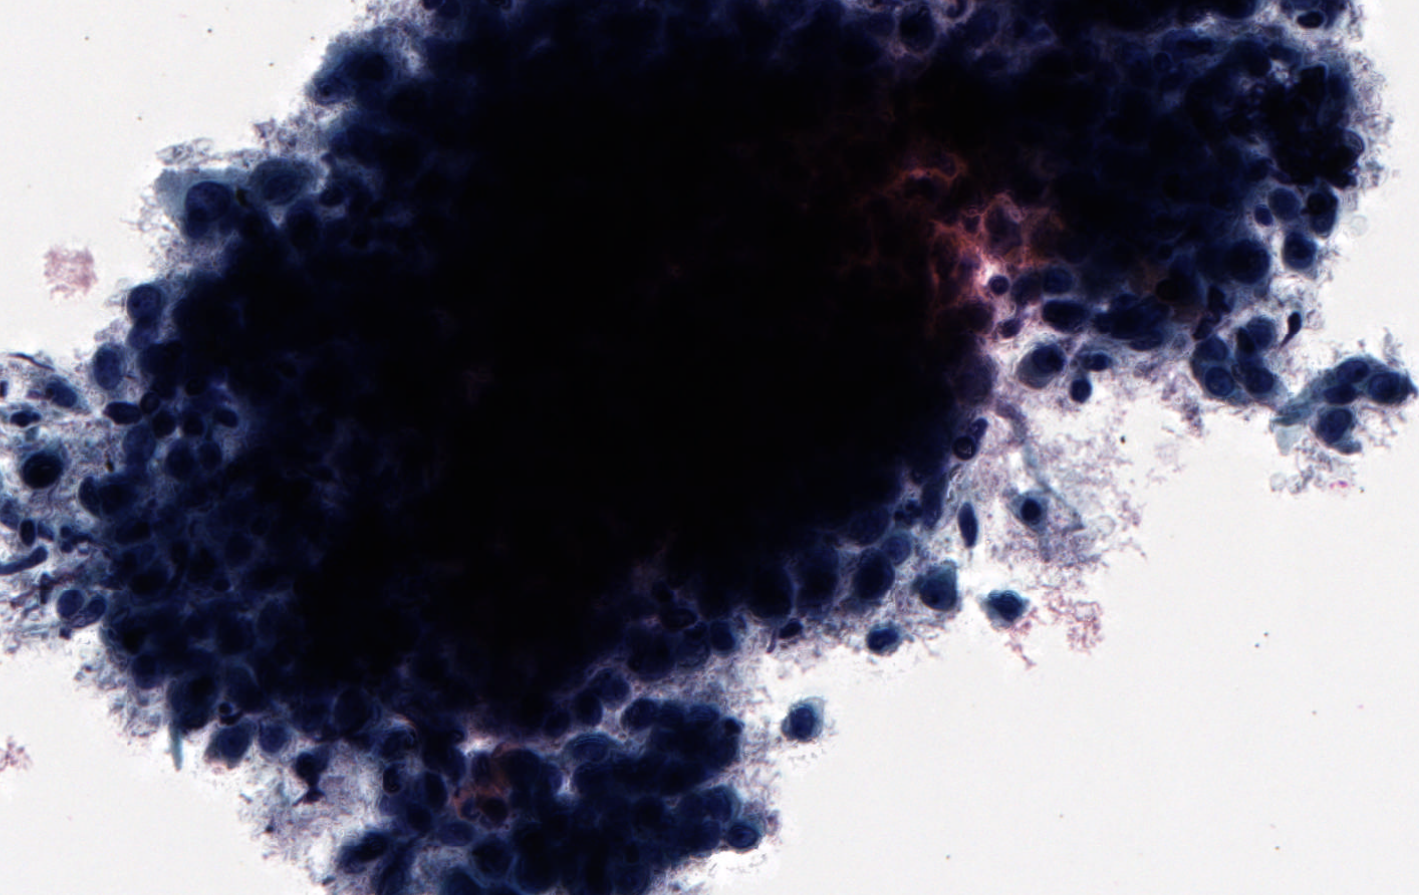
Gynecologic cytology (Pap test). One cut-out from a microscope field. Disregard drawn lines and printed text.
Finding: ASC-H
Category: epithelial cell abnormality, squamous